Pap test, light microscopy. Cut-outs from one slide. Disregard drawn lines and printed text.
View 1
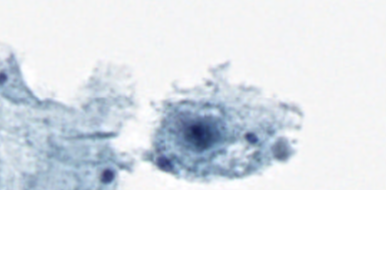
Trichomonas vaginalis. Category: organism.
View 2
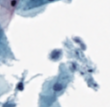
The finding here is Trichomonas vaginalis.
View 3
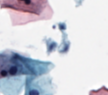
Trichomonas vaginalis. Category: organism.
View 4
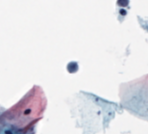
Trichomonas vaginalis. Category: organism.
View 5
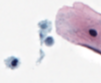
Trichomonas vaginalis. Category: organism.